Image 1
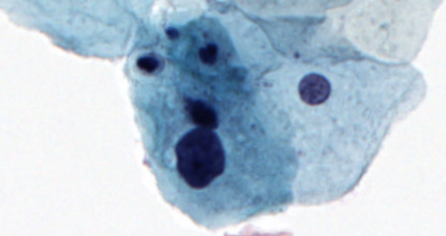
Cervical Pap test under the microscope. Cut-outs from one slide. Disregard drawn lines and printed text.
{"finding": "LSIL", "category": "epithelial cell abnormality, squamous"}
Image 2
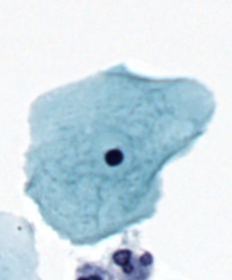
{"finding": "superficial squamous cell(s)", "category": "normal cellular component"}
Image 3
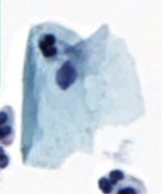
{"finding": "intermediate squamous cell(s)", "category": "normal cellular component"}
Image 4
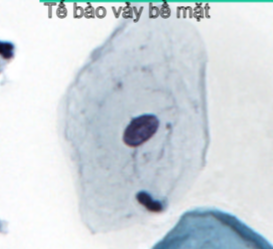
{"finding": "intermediate squamous cell(s)", "category": "normal cellular component"}
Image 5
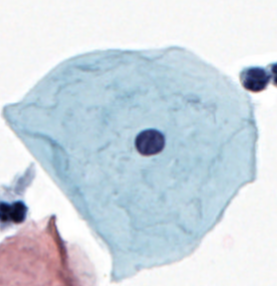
{"finding": "intermediate squamous cell(s)", "category": "normal cellular component"}
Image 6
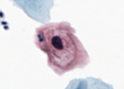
{"finding": "LSIL", "category": "epithelial cell abnormality, squamous"}